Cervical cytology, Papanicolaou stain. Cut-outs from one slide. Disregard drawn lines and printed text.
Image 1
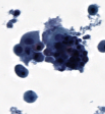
This shows parabasal cell(s).
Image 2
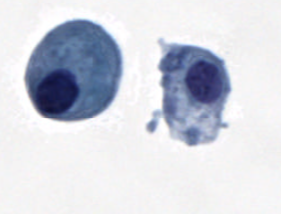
Seen here: parabasal cell(s) (category: normal cellular component).